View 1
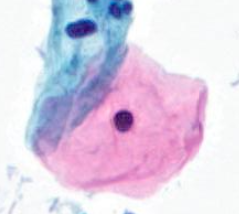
Cervical Pap test under the microscope.
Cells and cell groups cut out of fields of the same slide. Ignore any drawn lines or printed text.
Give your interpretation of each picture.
Seen here: superficial squamous cell(s) (category: normal cellular component).
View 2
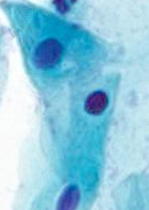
Interpretation: intermediate squamous cell(s).
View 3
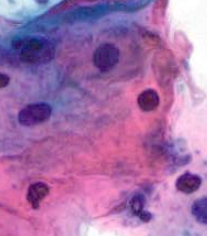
The finding here is superficial squamous cell(s).
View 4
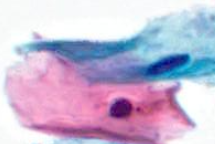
Seen here: superficial squamous cell(s) (category: normal cellular component).
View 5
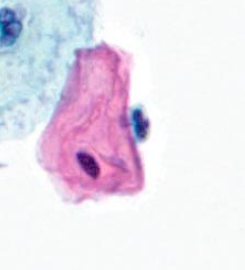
Interpretation: superficial squamous cell(s).
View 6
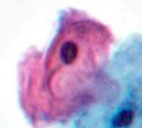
This shows superficial squamous cell(s).
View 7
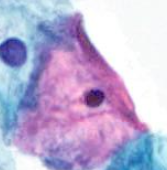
Superficial squamous cell(s).
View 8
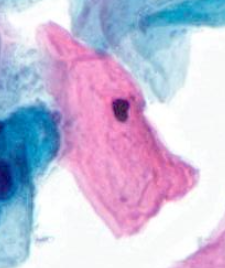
This shows superficial squamous cell(s).